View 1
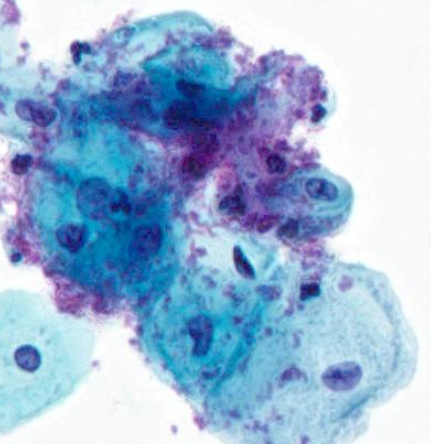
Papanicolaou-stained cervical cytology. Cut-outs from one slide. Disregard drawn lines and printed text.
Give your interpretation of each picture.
Interpretation: shift in flora suggestive of bacterial vaginosis.
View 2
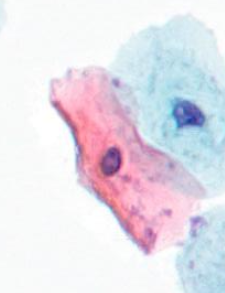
Superficial squamous cell(s). Category: normal cellular component.
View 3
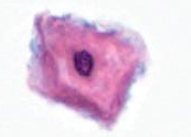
Seen here: superficial squamous cell(s) (category: normal cellular component).